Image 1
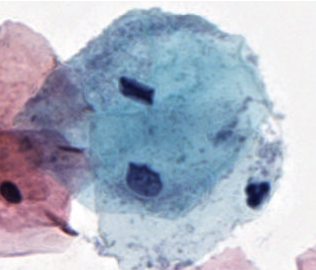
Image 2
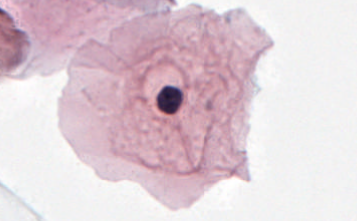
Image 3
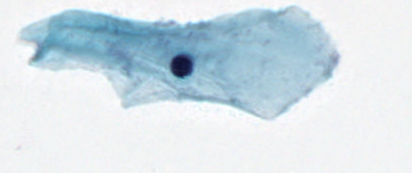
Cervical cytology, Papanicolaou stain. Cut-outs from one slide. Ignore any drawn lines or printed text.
{"image_1": "intermediate squamous cell(s)", "image_2": "superficial squamous cell(s)", "image_3": "intermediate squamous cell(s)"}